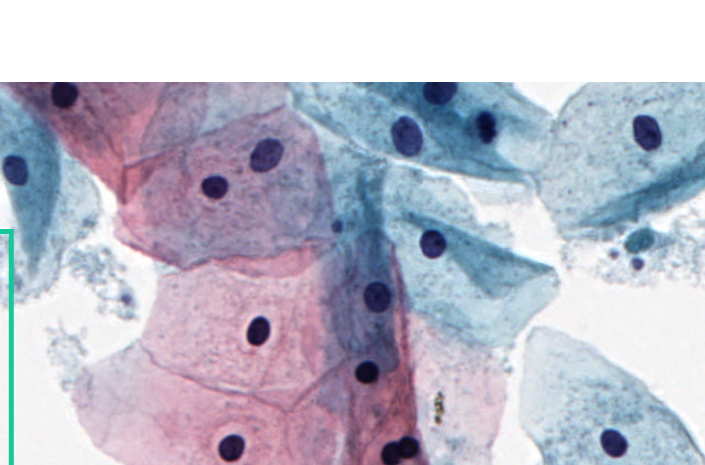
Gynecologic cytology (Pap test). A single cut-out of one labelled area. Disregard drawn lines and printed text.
Interpretation: Gardnerella vaginalis.